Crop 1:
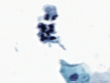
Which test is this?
Cervical Pap test under the microscope.
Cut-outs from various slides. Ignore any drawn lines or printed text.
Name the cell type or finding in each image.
The finding here is neutrophil(s).
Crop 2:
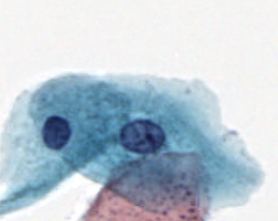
Intermediate squamous cell(s).
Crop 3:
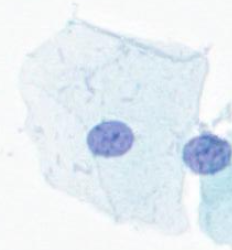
The finding here is intermediate squamous cell(s).
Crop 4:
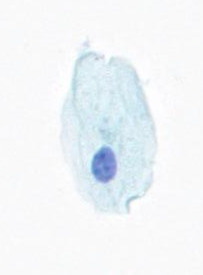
Intermediate squamous cell(s).
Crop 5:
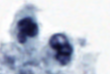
Neutrophil(s).